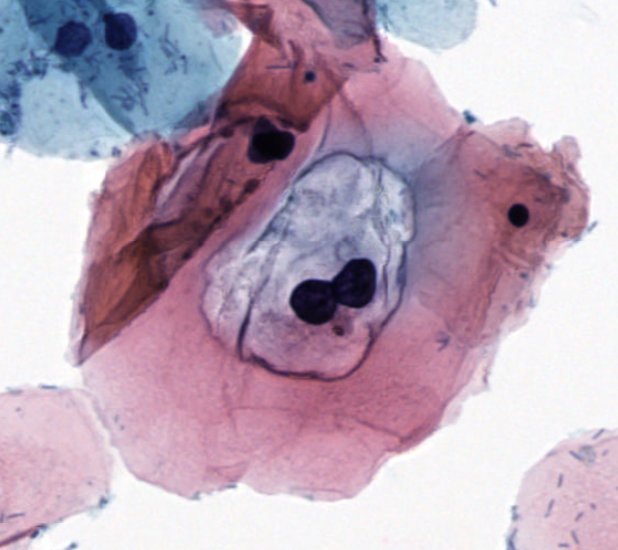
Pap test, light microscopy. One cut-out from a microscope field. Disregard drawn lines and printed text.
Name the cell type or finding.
Interpretation: low-grade squamous intraepithelial lesion (LSIL).